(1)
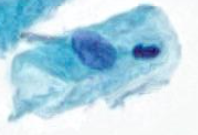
Gynecologic cytology (Pap test).
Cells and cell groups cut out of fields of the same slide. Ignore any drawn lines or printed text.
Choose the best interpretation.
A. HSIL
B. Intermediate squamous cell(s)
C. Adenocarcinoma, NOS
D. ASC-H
B. Intermediate squamous cell(s)
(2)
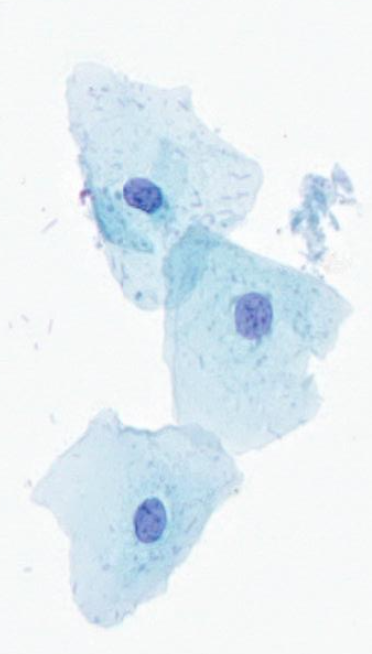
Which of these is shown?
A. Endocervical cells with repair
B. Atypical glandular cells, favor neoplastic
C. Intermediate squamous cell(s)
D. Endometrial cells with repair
C. Intermediate squamous cell(s)
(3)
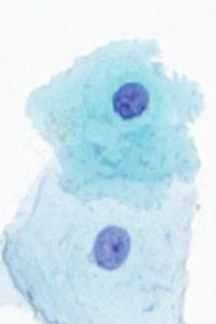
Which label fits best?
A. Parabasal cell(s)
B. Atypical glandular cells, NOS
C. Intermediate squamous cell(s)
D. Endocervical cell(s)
C. Intermediate squamous cell(s)